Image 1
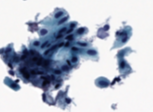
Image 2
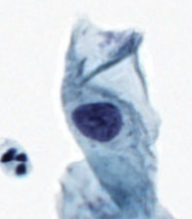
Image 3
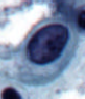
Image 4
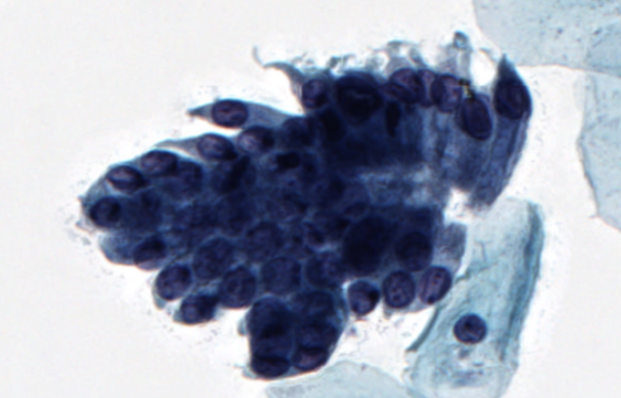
Cervical Pap test under the microscope.
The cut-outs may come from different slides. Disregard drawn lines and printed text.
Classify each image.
Image 1: squamous metaplasia
Image 2: atypical squamous cells of undetermined significance (ASC-US)
Image 3: HSIL
Image 4: endocervical glandular cell(s)